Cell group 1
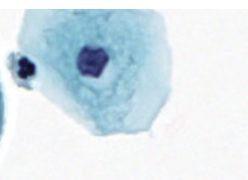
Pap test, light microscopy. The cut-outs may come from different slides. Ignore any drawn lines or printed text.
Intermediate squamous cell(s).
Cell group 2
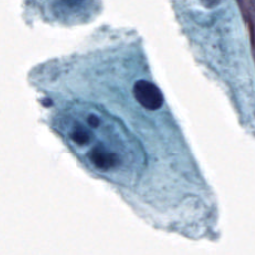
Gardnerella vaginalis. Category: organism.
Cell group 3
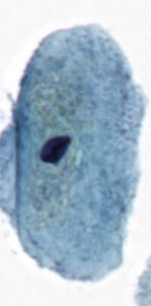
Superficial squamous cell(s). Category: normal cellular component.